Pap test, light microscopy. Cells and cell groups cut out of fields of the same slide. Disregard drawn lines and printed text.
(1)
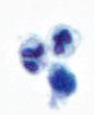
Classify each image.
Read as polymorphonuclear neutrophil(s).
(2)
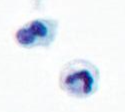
Polymorphonuclear neutrophil(s).
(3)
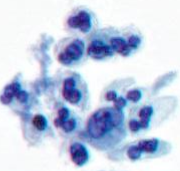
Interpretation: polymorphonuclear neutrophil(s).
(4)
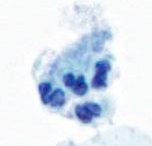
This shows polymorphonuclear neutrophil(s).
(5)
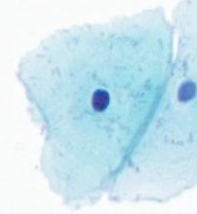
This shows intermediate squamous cell(s).
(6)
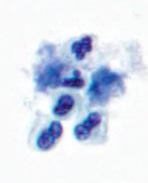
The finding here is polymorphonuclear neutrophil(s).